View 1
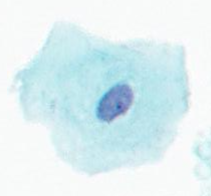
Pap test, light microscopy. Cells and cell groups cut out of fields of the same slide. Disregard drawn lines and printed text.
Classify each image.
Intermediate squamous cell(s).
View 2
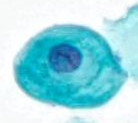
Interpretation: parabasal cell(s).
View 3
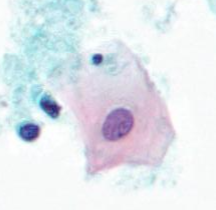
The finding here is keratotic change.